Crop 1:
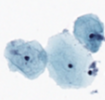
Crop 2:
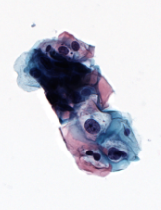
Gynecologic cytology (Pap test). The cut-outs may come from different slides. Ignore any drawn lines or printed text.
Crop 1: superficial squamous cell(s)
Crop 2: low-grade squamous intraepithelial lesion (LSIL)